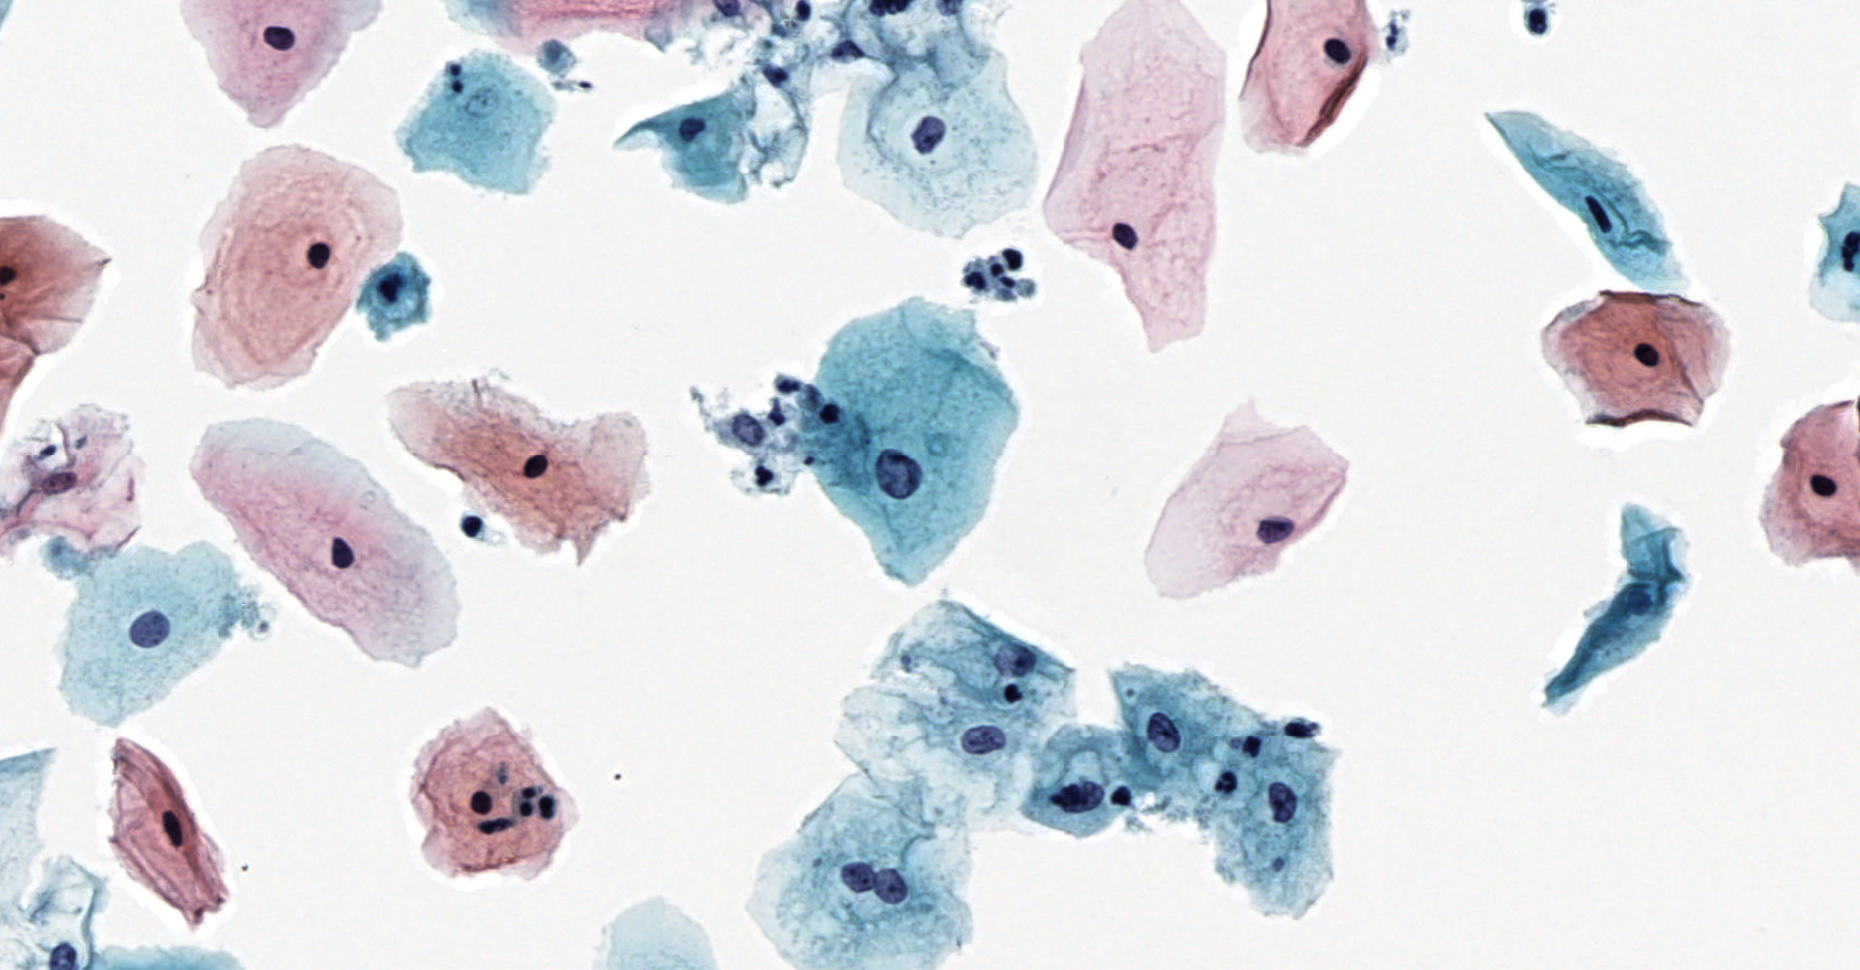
Pap test, light microscopy.
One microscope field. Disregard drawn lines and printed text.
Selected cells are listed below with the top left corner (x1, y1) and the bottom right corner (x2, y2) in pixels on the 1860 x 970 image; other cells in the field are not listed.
- x1=735, y1=276, x2=1124, y2=622: squamous cell(s) with repair